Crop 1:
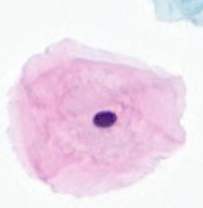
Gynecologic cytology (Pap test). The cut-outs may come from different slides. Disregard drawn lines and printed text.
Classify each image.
The finding here is superficial squamous cell(s).
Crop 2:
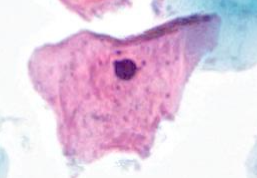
Superficial squamous cell(s). Category: normal cellular component.